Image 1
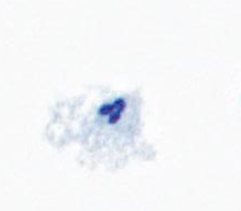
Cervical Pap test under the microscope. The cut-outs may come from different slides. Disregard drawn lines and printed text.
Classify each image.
This shows polymorphonuclear neutrophil(s).
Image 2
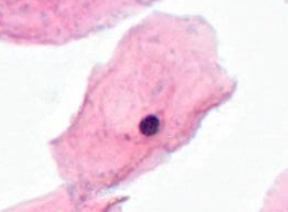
Seen here: superficial squamous cell(s) (category: normal cellular component).
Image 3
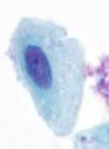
Interpretation: intermediate squamous cell(s).
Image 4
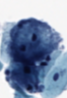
Read as Gardnerella vaginalis (shift in flora suggestive of bacterial vaginosis).
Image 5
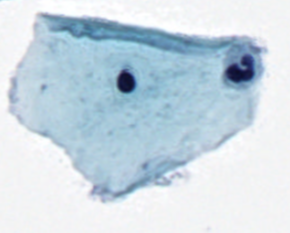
Superficial squamous cell(s).